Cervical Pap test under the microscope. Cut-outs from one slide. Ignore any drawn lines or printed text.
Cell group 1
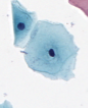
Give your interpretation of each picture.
The finding here is intermediate squamous cell(s).
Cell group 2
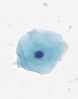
Superficial squamous cell(s). Category: normal cellular component.
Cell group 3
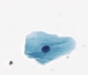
Read as intermediate squamous cell(s).
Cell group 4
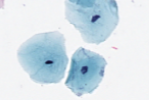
Interpretation: intermediate squamous cell(s).
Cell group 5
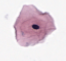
Interpretation: superficial squamous cell(s).
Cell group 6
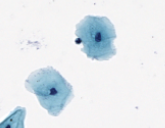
Seen here: intermediate squamous cell(s) (category: normal cellular component).
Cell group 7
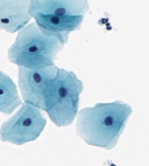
This shows intermediate squamous cell(s).
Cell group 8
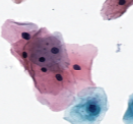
This shows superficial squamous cell(s).